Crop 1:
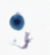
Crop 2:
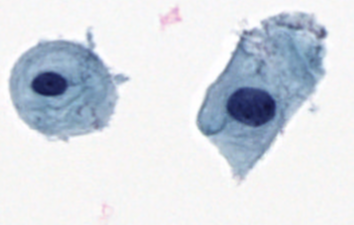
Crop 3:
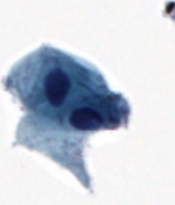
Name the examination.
Pap test, light microscopy.
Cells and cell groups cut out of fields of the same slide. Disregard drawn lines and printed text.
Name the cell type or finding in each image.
Crop 1: squamous metaplasia
Crop 2: squamous metaplasia
Crop 3: squamous metaplasia